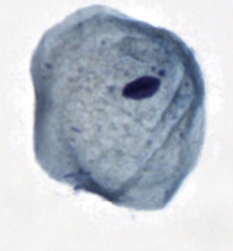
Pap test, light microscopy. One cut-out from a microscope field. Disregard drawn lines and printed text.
Intermediate squamous cell(s). Category: normal cellular component.